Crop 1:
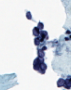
Cervical Pap test under the microscope.
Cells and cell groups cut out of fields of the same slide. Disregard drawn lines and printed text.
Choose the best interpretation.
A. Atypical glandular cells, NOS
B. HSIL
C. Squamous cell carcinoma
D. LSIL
B. HSIL
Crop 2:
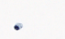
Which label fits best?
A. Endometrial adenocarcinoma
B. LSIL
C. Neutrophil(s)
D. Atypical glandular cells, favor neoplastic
C. Neutrophil(s)
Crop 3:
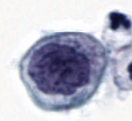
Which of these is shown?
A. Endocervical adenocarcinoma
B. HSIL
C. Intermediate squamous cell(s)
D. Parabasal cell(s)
B. HSIL